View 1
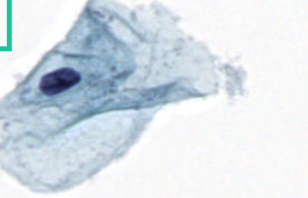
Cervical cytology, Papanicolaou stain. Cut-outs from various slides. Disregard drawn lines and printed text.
The finding here is intermediate squamous cell(s).
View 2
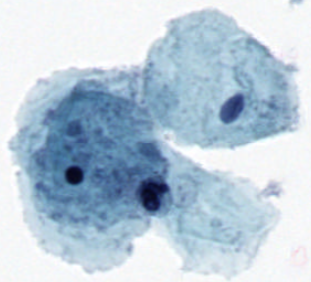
Read as intermediate squamous cell(s).